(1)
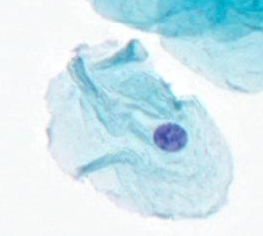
Cervical Pap test under the microscope.
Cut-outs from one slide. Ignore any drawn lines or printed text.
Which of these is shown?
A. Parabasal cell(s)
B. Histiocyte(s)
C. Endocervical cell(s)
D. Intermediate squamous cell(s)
D. Intermediate squamous cell(s)
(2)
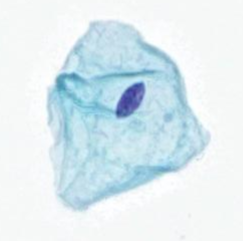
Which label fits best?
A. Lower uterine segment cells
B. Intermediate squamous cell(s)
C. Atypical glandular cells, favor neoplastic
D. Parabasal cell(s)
B. Intermediate squamous cell(s)
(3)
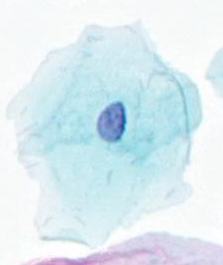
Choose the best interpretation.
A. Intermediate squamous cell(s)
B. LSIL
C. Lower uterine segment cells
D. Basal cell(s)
A. Intermediate squamous cell(s)